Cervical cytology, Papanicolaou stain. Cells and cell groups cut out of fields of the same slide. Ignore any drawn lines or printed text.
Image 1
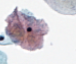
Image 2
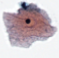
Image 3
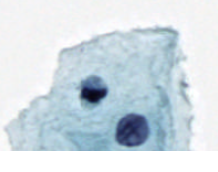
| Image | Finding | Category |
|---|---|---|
| 1 | superficial squamous cell(s) | normal cellular component |
| 2 | superficial squamous cell(s) | normal cellular component |
| 3 | intermediate squamous cell(s) | normal cellular component |